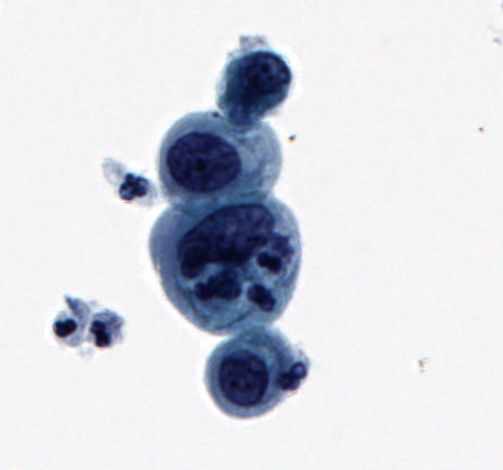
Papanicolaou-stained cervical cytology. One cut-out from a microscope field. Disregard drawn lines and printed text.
This shows atypical squamous cells, cannot exclude HSIL (ASC-H).